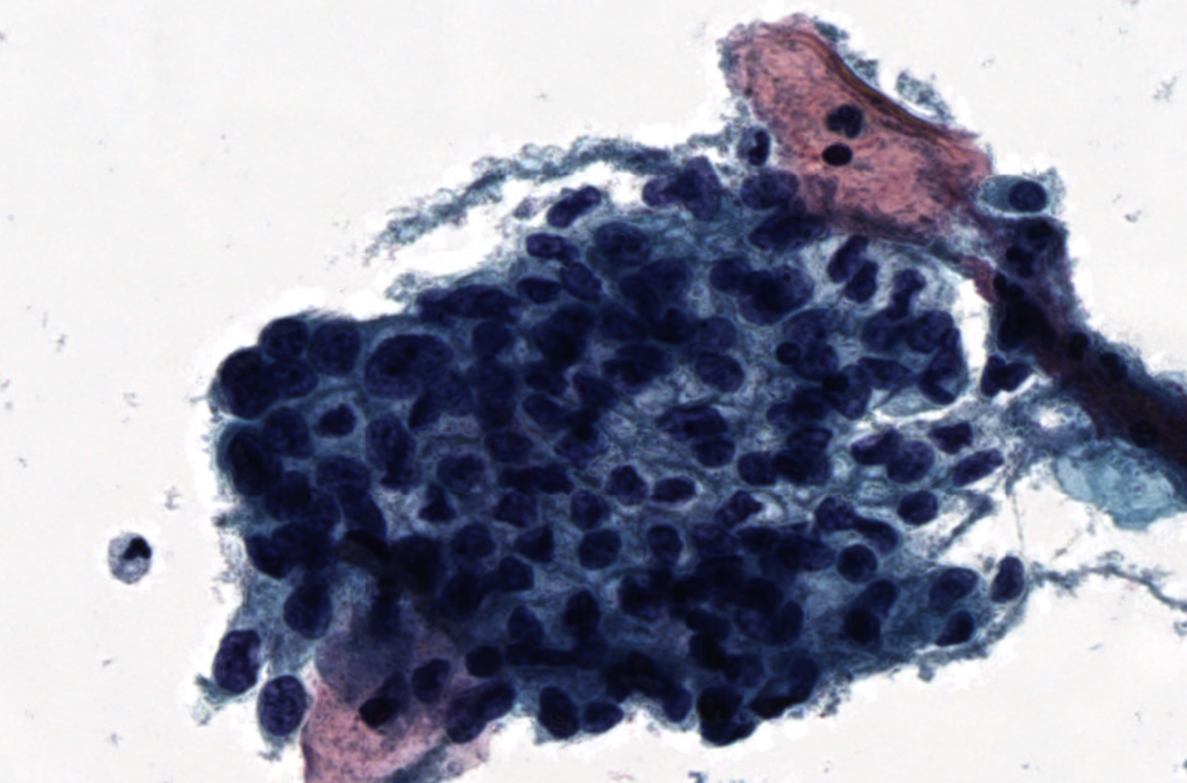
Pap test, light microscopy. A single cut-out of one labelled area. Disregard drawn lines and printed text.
Finding: endocervical cell(s)
Category: normal cellular component